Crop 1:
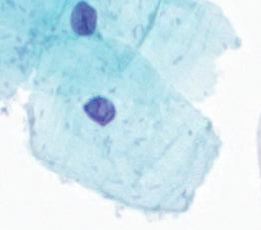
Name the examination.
Pap test, light microscopy.
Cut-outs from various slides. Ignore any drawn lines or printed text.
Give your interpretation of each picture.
The finding here is intermediate squamous cell(s).
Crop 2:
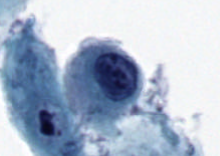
ASC-H.
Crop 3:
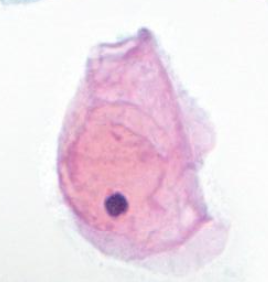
Interpretation: superficial squamous cell(s).
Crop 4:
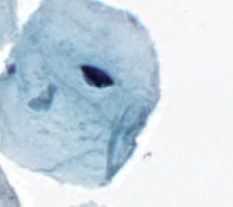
This shows superficial squamous cell(s).
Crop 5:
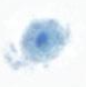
Trichomonas vaginalis.